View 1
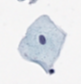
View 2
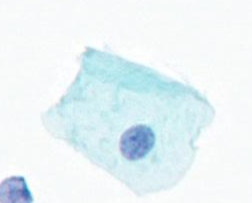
Gynecologic cytology (Pap test).
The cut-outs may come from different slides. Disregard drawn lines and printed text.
View 1: intermediate squamous cell(s)
View 2: intermediate squamous cell(s)